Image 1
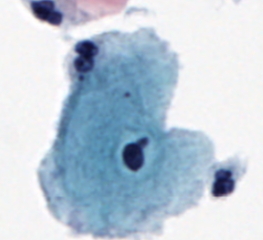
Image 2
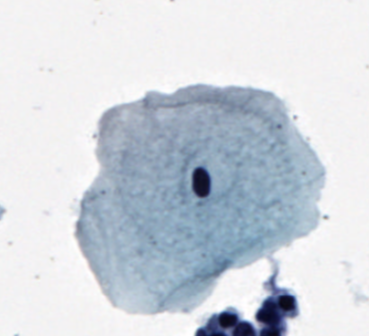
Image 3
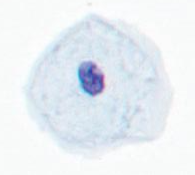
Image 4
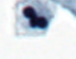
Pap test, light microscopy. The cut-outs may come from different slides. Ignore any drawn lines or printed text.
Image 1: superficial squamous cell(s)
Image 2: superficial squamous cell(s)
Image 3: intermediate squamous cell(s)
Image 4: polymorphonuclear neutrophil(s)